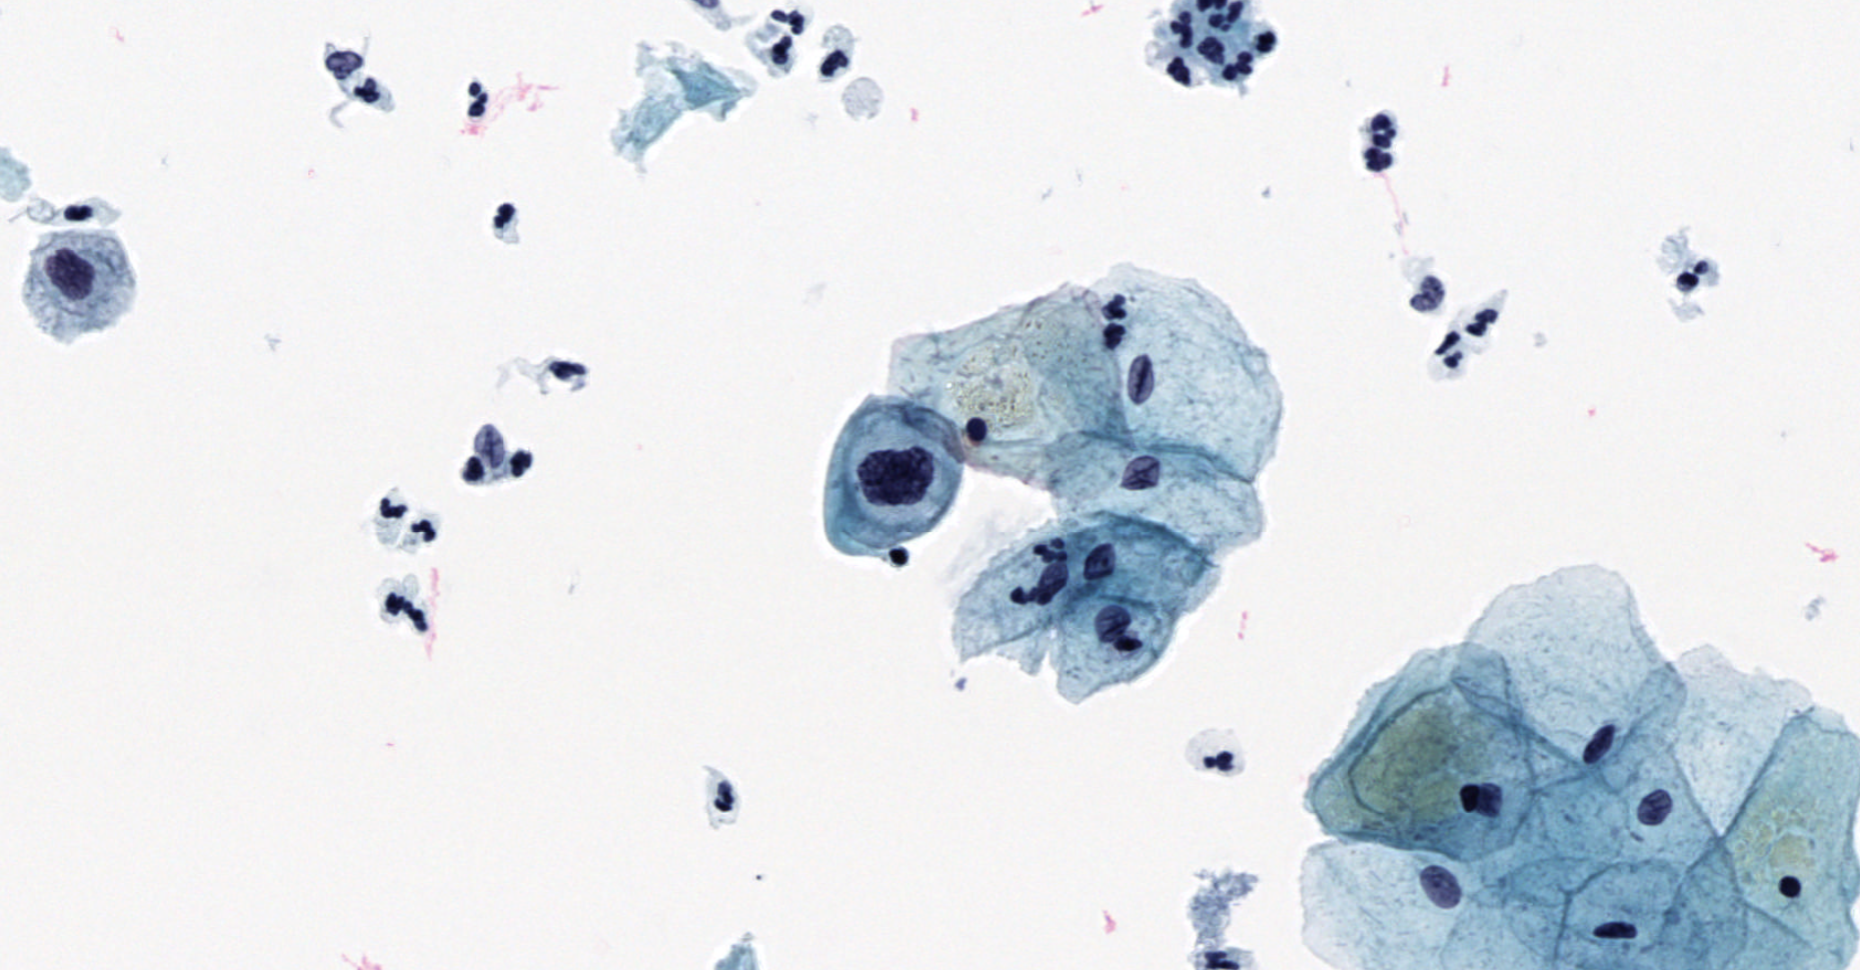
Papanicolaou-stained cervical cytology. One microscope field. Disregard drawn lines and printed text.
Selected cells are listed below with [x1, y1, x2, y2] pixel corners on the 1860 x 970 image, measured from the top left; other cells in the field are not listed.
- [0, 187, 198, 410]: ASC-H
- [690, 307, 1112, 657]: ASC-H
- [1274, 569, 1617, 895]: superficial squamous cell(s)